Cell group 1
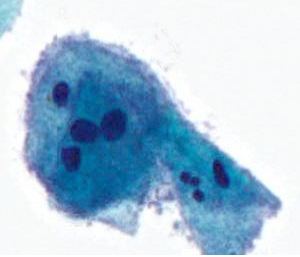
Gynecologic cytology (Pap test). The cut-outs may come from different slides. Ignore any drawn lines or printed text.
Finding: Gardnerella vaginalis
Category: organism
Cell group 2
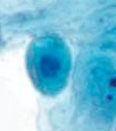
Finding: squamous metaplasia
Category: non-neoplastic finding
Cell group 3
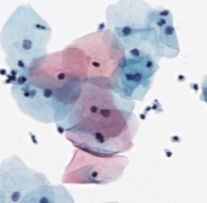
Finding: superficial squamous cell(s)
Category: normal cellular component
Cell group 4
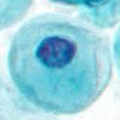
Finding: squamous metaplasia
Category: non-neoplastic finding